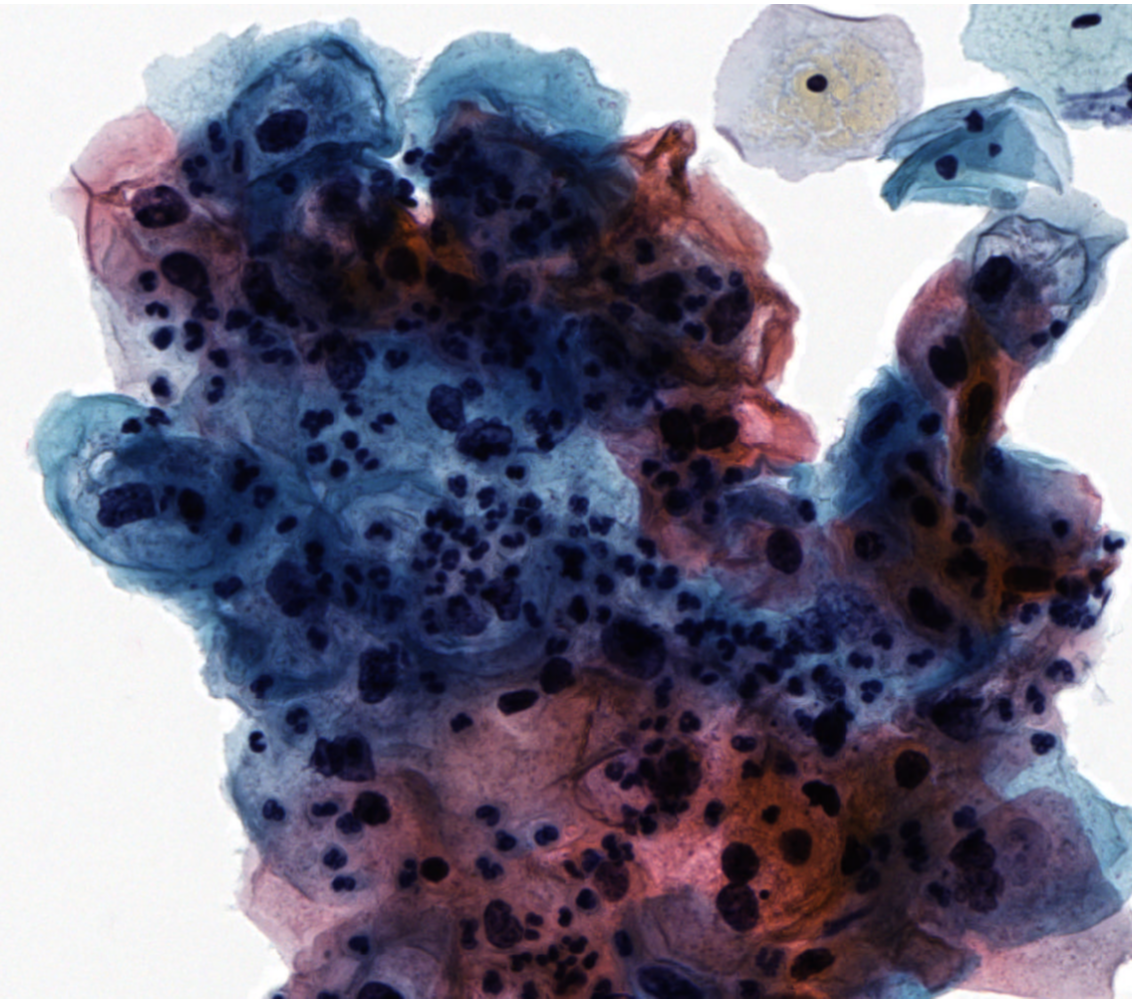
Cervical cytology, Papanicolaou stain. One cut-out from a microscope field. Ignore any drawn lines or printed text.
Finding: low-grade squamous intraepithelial lesion (LSIL)
Category: epithelial cell abnormality, squamous